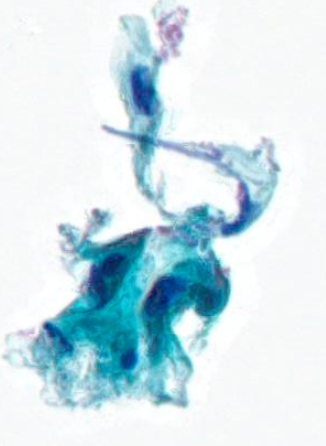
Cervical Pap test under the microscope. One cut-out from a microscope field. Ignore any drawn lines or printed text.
{"finding": "squamous metaplasia", "category": "non-neoplastic finding"}